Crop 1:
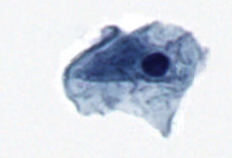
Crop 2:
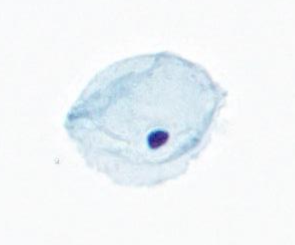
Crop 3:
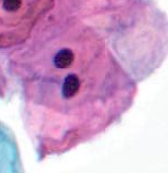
Papanicolaou-stained cervical cytology.
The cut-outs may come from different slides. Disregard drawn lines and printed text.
Crop 1: intermediate squamous cell(s)
Crop 2: superficial squamous cell(s)
Crop 3: superficial squamous cell(s)